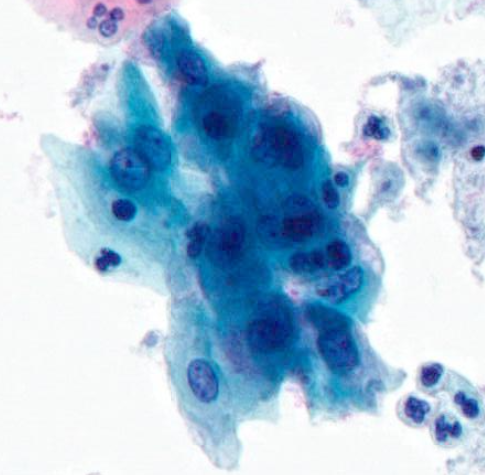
Pap test, light microscopy.
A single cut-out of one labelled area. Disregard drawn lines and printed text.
{"finding": "squamous metaplasia", "category": "non-neoplastic finding"}